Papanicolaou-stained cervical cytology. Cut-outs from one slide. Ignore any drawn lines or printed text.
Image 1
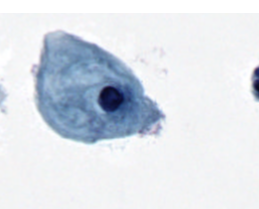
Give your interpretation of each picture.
Seen here: squamous metaplasia (category: non-neoplastic finding).
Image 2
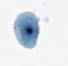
Interpretation: squamous metaplasia.
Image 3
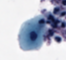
Seen here: squamous metaplasia (category: non-neoplastic finding).
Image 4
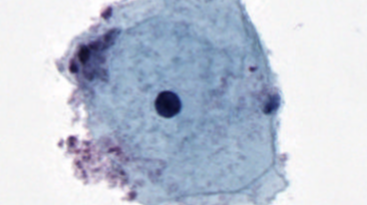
Seen here: intermediate squamous cell(s) (category: normal cellular component).
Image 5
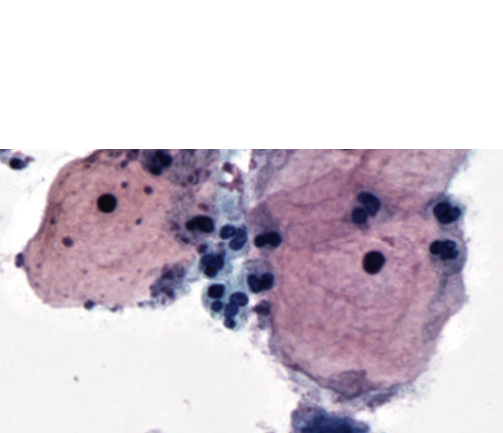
Superficial squamous cell(s). Category: normal cellular component.